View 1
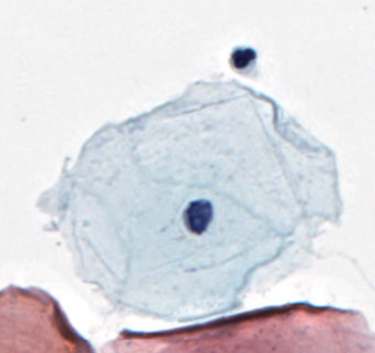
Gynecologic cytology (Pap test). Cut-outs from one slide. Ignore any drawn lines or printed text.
Finding: intermediate squamous cell(s)
Category: normal cellular component
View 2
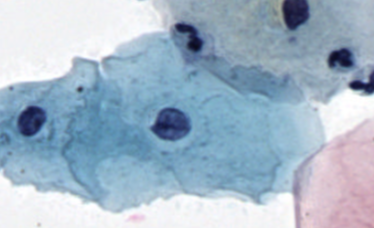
Finding: intermediate squamous cell(s)
Category: normal cellular component